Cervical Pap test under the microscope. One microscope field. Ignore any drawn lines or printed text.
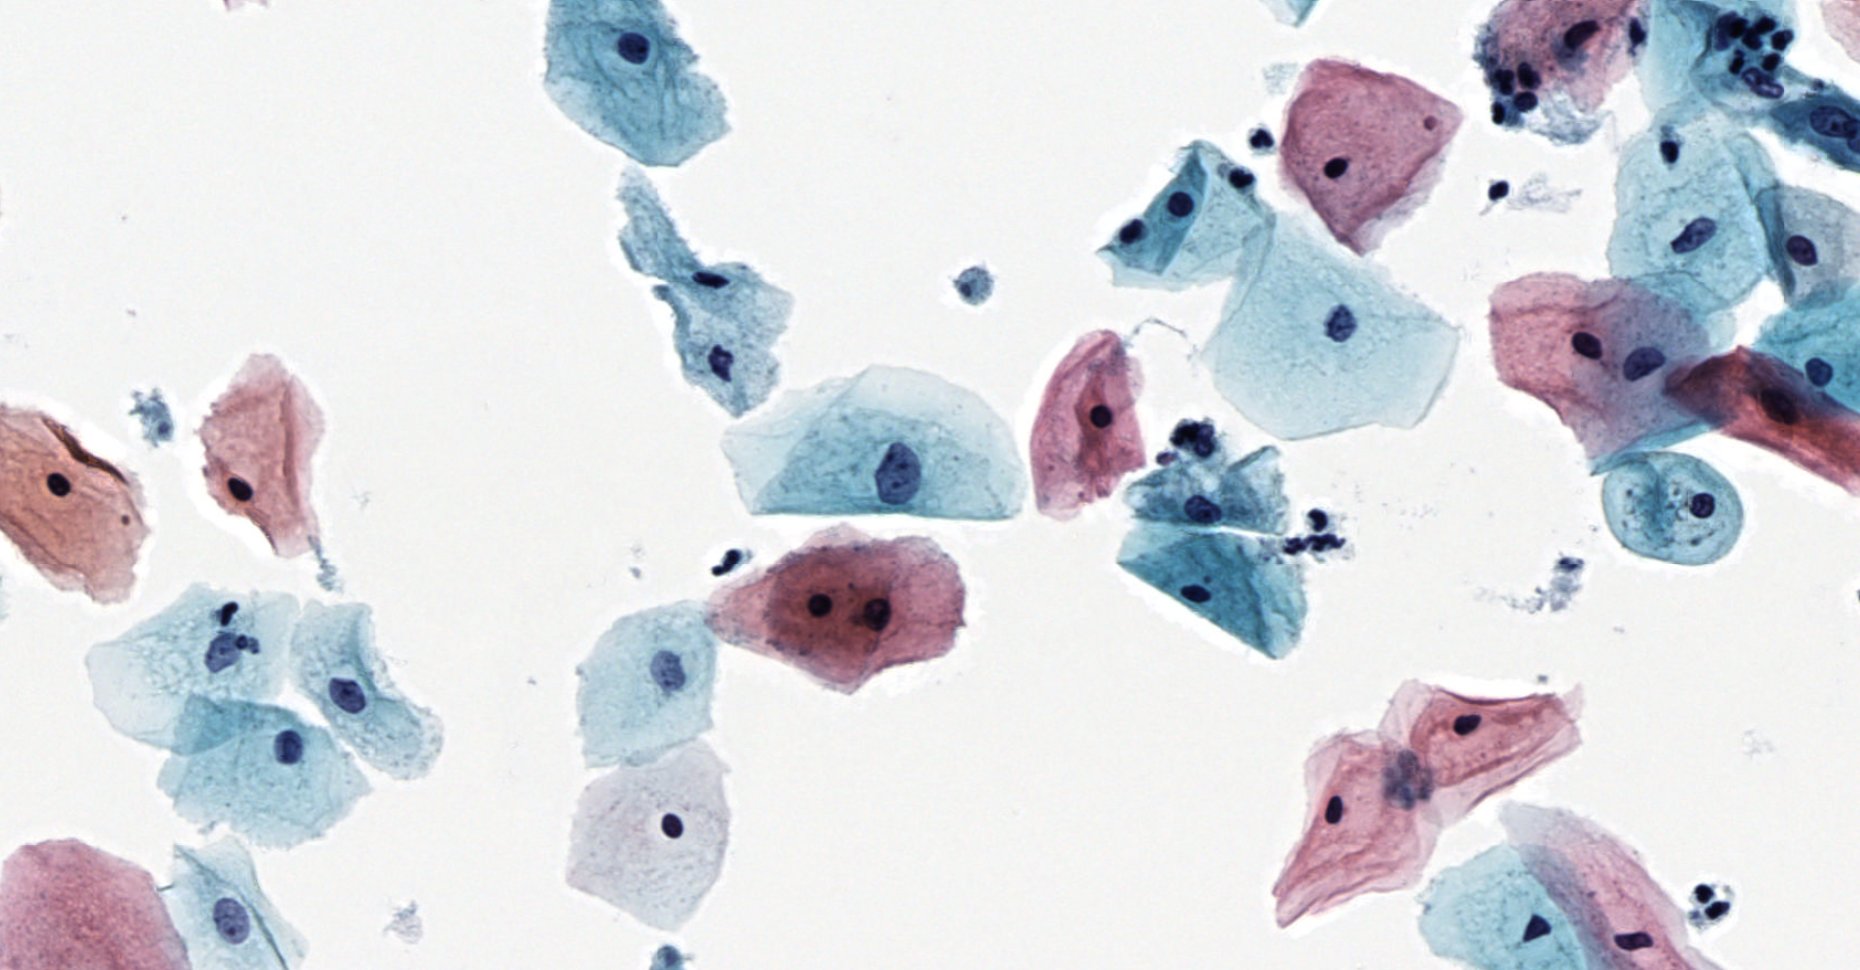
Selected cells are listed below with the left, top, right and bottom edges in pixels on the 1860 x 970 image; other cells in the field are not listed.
Squamous cell(s) with repair at left=681, top=289, right=1099, bottom=651